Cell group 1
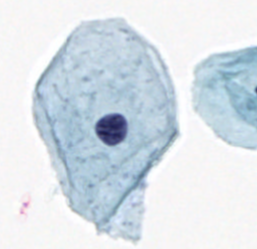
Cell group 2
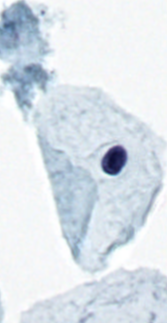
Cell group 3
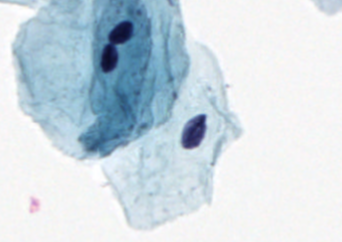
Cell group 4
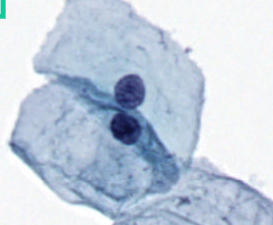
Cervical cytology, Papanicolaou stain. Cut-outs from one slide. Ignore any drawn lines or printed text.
Cell group 1: intermediate squamous cell(s)
Cell group 2: intermediate squamous cell(s)
Cell group 3: intermediate squamous cell(s)
Cell group 4: intermediate squamous cell(s)